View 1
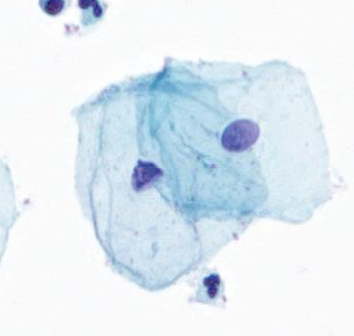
Papanicolaou-stained cervical cytology.
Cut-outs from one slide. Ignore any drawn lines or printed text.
This shows intermediate squamous cell(s).
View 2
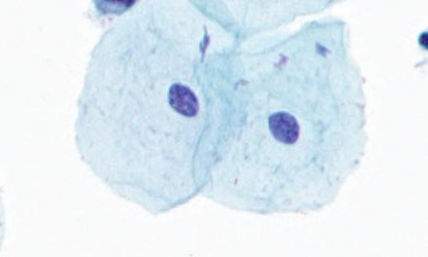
This shows intermediate squamous cell(s).
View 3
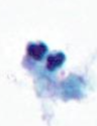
This shows neutrophil(s).